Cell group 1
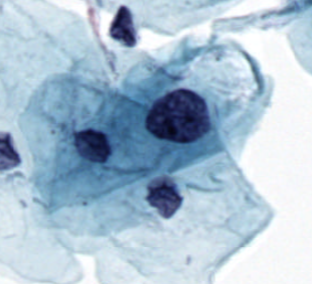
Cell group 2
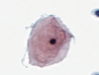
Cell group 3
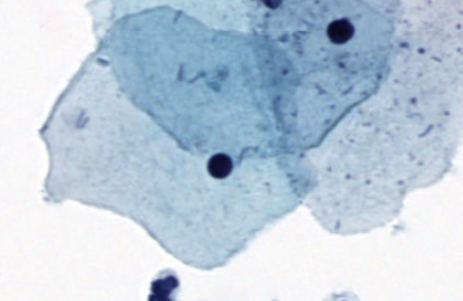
Gynecologic cytology (Pap test).
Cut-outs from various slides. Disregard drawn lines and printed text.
Cell group 1: LSIL
Cell group 2: superficial squamous cell(s)
Cell group 3: superficial squamous cell(s)